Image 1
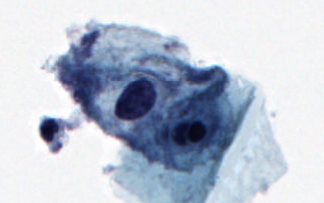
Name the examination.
Pap test, light microscopy.
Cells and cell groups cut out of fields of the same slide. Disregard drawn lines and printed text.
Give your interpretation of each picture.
Gardnerella vaginalis (shift in flora suggestive of bacterial vaginosis). Category: organism.
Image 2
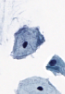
This shows Gardnerella vaginalis (shift in flora suggestive of bacterial vaginosis).
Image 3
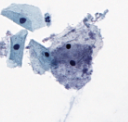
Gardnerella vaginalis (shift in flora suggestive of bacterial vaginosis).
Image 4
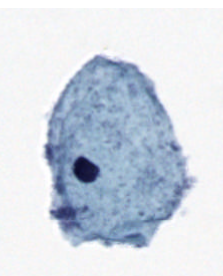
Gardnerella vaginalis (shift in flora suggestive of bacterial vaginosis). Category: organism.